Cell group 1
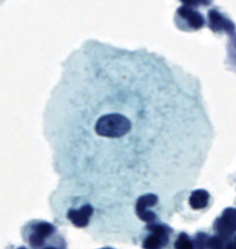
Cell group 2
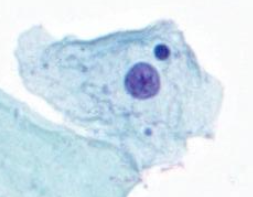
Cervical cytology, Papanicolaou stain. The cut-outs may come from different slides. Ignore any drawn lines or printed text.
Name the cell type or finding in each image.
Cell group 1: intermediate squamous cell(s)
Cell group 2: intermediate squamous cell(s)